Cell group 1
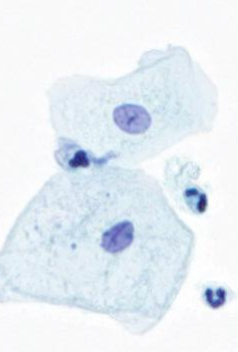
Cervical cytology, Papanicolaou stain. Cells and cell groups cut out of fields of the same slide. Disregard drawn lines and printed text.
Intermediate squamous cell(s). Category: normal cellular component.
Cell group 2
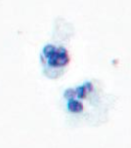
The finding here is neutrophil(s).
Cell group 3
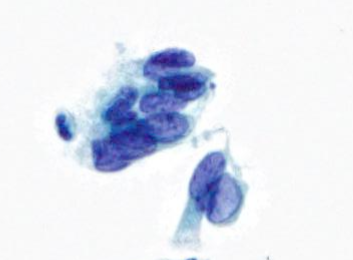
Interpretation: atypical endocervical cells, favor neoplastic.
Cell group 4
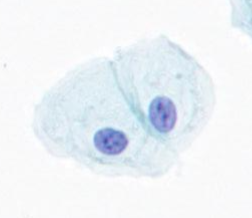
Intermediate squamous cell(s).
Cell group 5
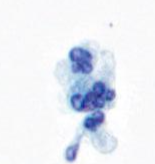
Neutrophil(s).